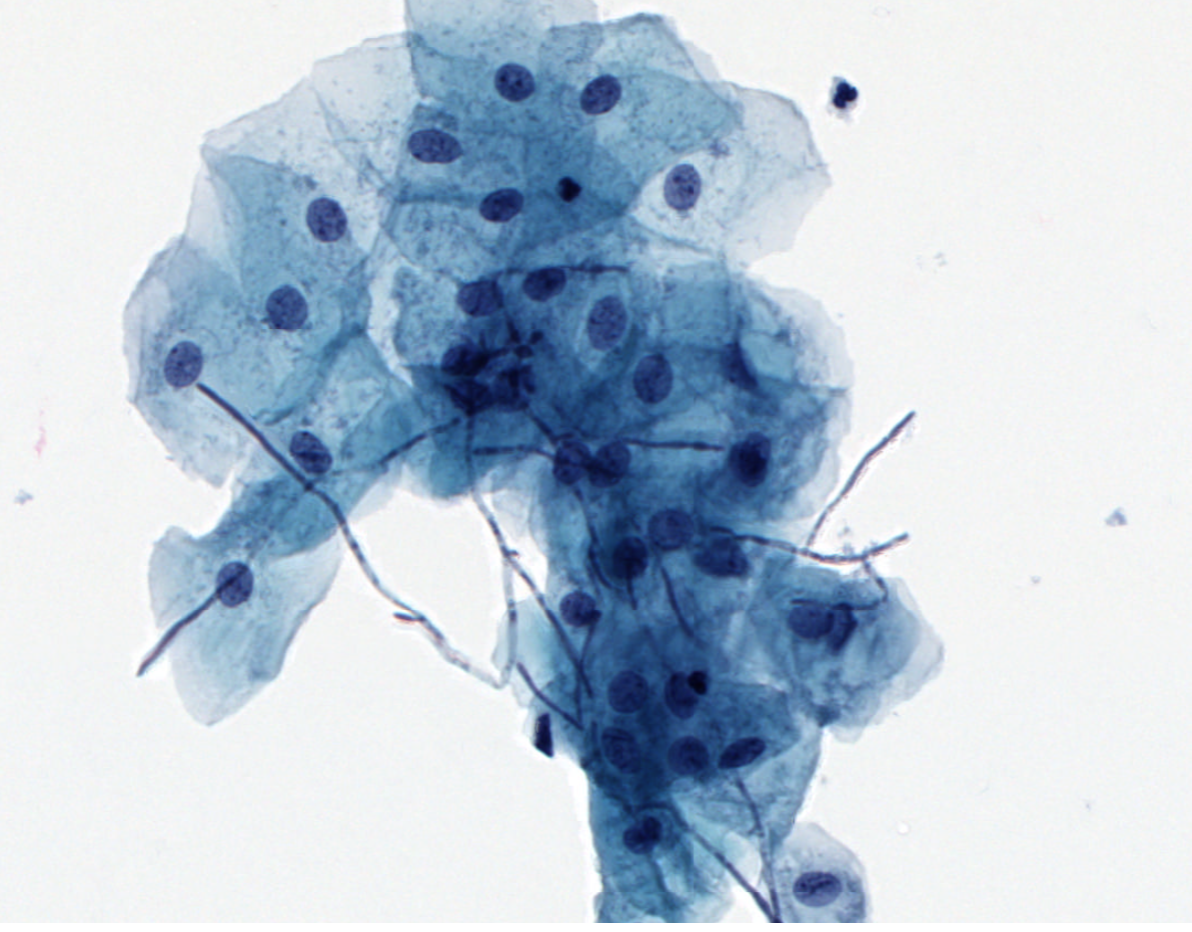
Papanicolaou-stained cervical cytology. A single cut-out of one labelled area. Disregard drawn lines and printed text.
{"finding": "Candida spp.", "category": "organism"}